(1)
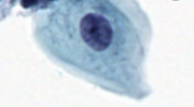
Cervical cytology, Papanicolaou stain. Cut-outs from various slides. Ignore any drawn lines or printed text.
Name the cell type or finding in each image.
Intermediate squamous cell(s). Category: normal cellular component.
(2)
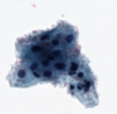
Interpretation: parabasal cell(s).
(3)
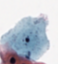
Interpretation: superficial squamous cell(s).
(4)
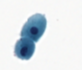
Read as squamous metaplasia.